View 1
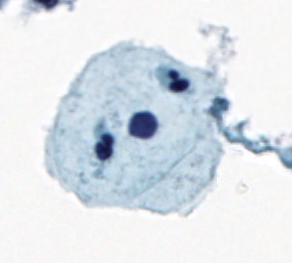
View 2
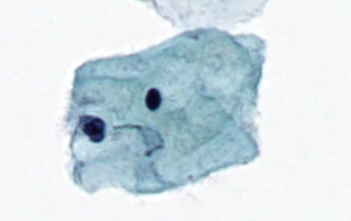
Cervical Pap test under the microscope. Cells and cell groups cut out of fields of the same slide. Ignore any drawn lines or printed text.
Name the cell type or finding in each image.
View 1: superficial squamous cell(s)
View 2: superficial squamous cell(s)